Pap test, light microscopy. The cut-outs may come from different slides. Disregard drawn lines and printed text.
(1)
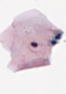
This shows superficial squamous cell(s).
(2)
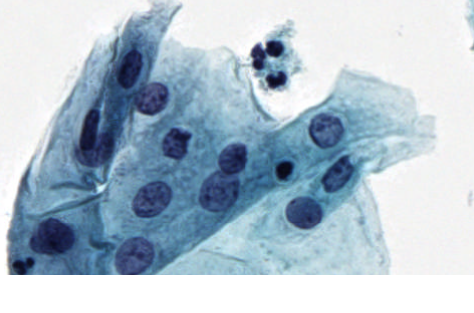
Intermediate squamous cell(s). Category: normal cellular component.
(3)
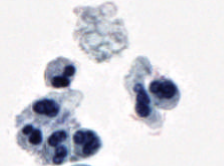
The finding here is polymorphonuclear neutrophil(s).
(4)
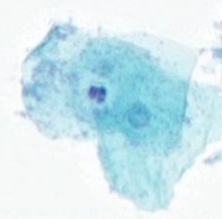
Intermediate squamous cell(s).
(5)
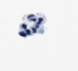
This shows polymorphonuclear neutrophil(s).
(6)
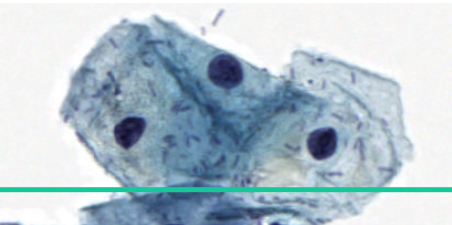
This shows intermediate squamous cell(s).
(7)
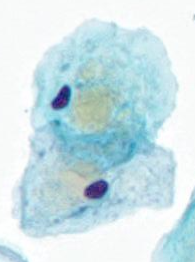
The finding here is superficial squamous cell(s).
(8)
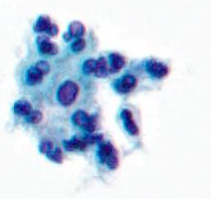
Interpretation: polymorphonuclear neutrophil(s).